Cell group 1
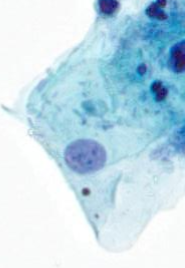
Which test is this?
Gynecologic cytology (Pap test).
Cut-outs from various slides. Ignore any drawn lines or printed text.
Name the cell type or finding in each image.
Seen here: intermediate squamous cell(s) (category: normal cellular component).
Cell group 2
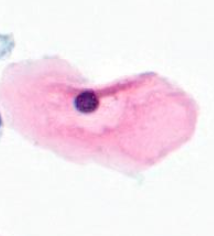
Read as superficial squamous cell(s).
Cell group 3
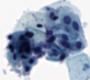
Seen here: atypical squamous cells, cannot exclude HSIL (ASC-H) (category: epithelial cell abnormality, squamous).
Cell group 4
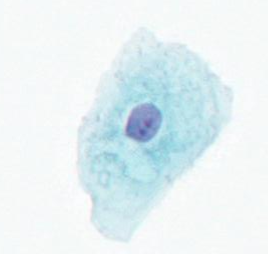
Squamous cell(s) with a perinuclear halo.
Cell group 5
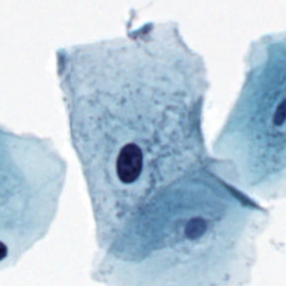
Seen here: intermediate squamous cell(s) (category: normal cellular component).
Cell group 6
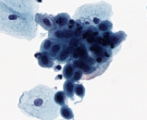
Seen here: squamous metaplasia (category: non-neoplastic finding).
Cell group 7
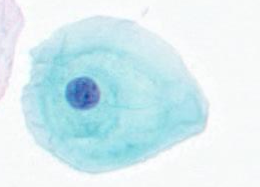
This shows intermediate squamous cell(s).
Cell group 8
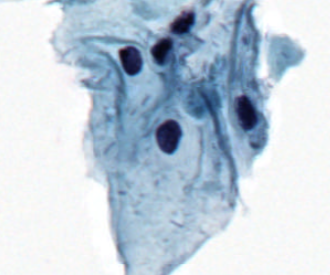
Seen here: intermediate squamous cell(s) (category: normal cellular component).